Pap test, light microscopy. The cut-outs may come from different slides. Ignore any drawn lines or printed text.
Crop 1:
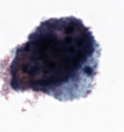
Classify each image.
Shift in flora suggestive of bacterial vaginosis. Category: organism.
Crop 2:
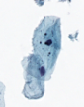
Interpretation: superficial squamous cell(s).
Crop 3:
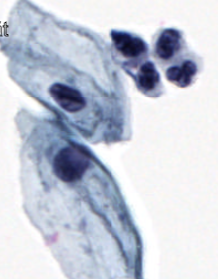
Interpretation: intermediate squamous cell(s).
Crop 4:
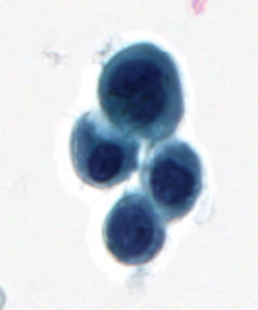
This shows HSIL.
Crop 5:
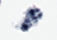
This shows polymorphonuclear neutrophil(s).